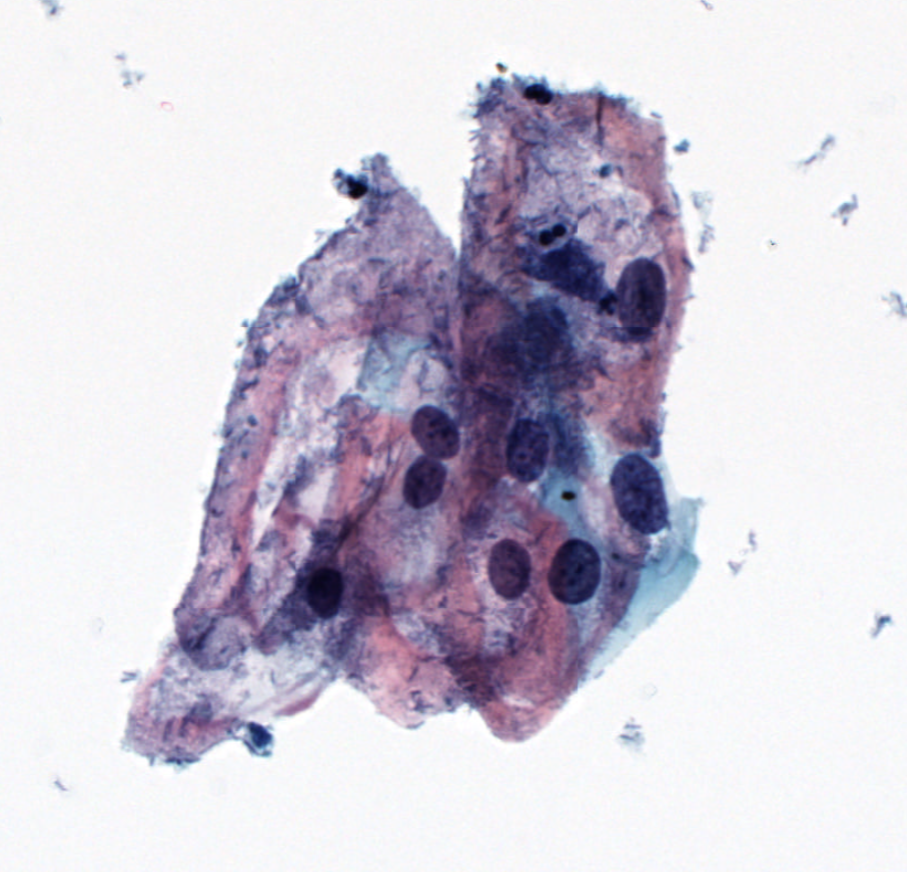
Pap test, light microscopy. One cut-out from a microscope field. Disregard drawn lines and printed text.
LSIL. Category: epithelial cell abnormality, squamous.